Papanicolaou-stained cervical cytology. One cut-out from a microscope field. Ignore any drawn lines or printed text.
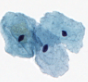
The finding here is superficial squamous cell(s).